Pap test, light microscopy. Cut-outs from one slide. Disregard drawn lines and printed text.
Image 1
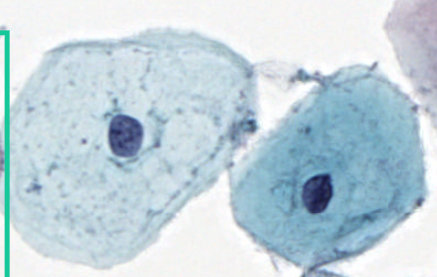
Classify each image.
The finding here is intermediate squamous cell(s).
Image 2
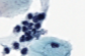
This shows polymorphonuclear neutrophil(s).
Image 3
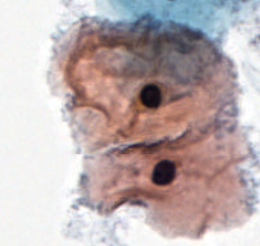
This shows superficial squamous cell(s).
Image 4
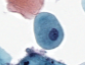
Interpretation: squamous metaplasia.
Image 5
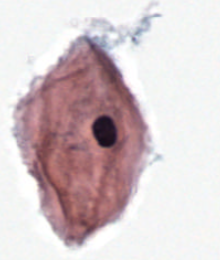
Superficial squamous cell(s).